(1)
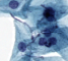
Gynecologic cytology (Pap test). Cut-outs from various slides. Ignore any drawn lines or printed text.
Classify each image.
Read as fungal organisms morphologically consistent with Candida spp.
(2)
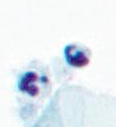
This shows polymorphonuclear neutrophil(s).
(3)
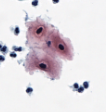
This shows squamous cell(s) with a perinuclear halo.
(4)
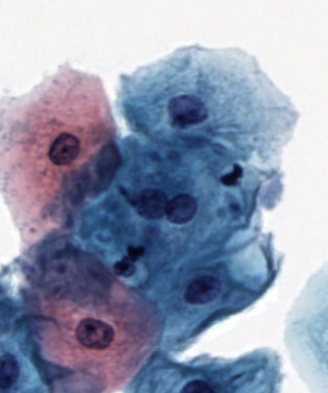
The finding here is intermediate squamous cell(s).
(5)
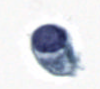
The finding here is endocervical cell(s).
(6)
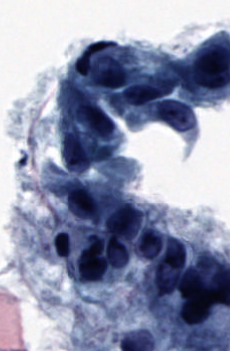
The finding here is endocervical cell(s).